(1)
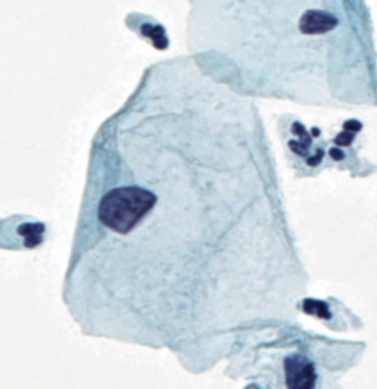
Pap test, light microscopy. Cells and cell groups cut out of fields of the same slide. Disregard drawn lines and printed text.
Seen here: intermediate squamous cell(s) (category: normal cellular component).
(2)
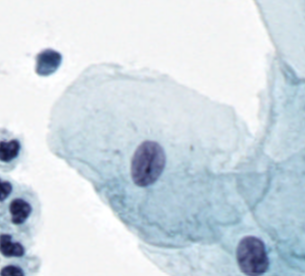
Interpretation: intermediate squamous cell(s).
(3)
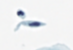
Endocervical cell(s). Category: normal cellular component.
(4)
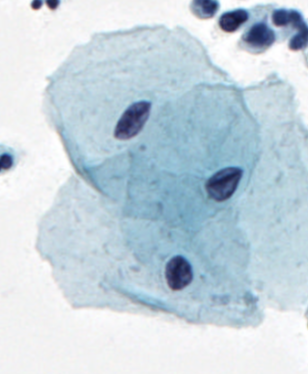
Seen here: intermediate squamous cell(s) (category: normal cellular component).